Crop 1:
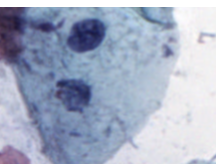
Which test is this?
Pap test, light microscopy.
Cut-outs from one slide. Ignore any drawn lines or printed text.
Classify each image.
Intermediate squamous cell(s). Category: normal cellular component.
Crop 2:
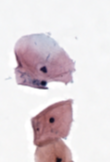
This shows superficial squamous cell(s).
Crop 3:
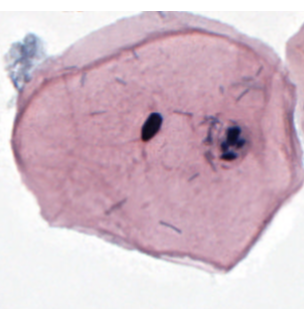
Superficial squamous cell(s). Category: normal cellular component.
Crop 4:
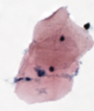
This shows superficial squamous cell(s).
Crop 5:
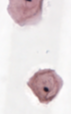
Read as superficial squamous cell(s).
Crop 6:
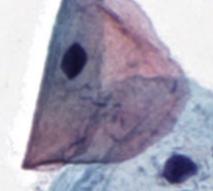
Superficial squamous cell(s).